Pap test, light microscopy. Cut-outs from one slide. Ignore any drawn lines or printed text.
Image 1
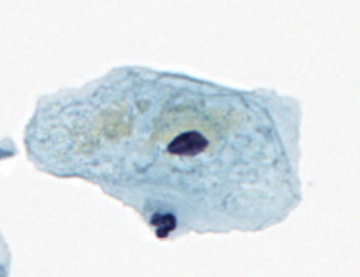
Seen here: intermediate squamous cell(s) (category: normal cellular component).
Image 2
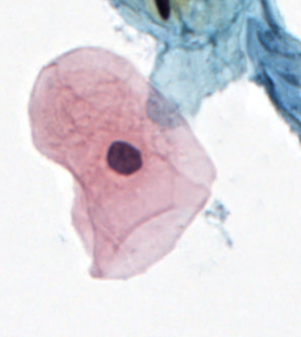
This shows superficial squamous cell(s).